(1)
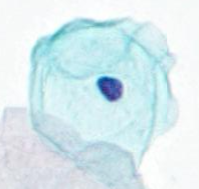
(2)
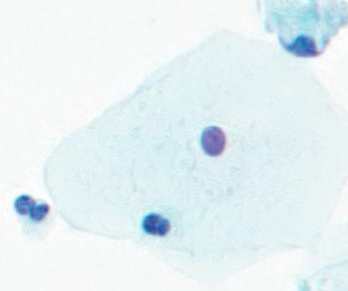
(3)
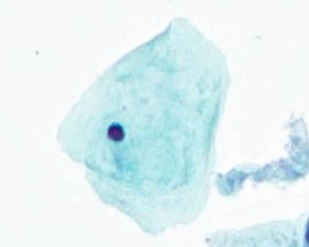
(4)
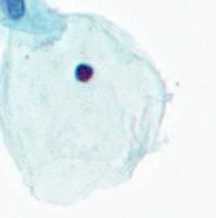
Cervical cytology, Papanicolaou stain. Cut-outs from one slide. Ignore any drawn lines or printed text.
Image 1: atypical squamous cells of undetermined significance (ASC-US)
Image 2: superficial squamous cell(s)
Image 3: superficial squamous cell(s)
Image 4: superficial squamous cell(s)